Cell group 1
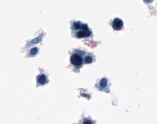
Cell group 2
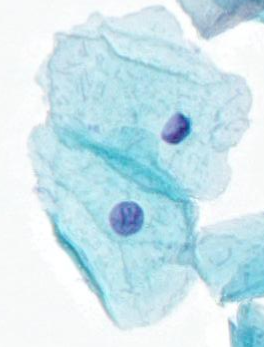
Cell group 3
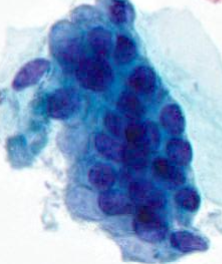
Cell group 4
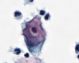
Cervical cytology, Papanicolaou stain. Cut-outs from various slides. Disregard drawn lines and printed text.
{"cell_group_1": "HSIL", "cell_group_2": "intermediate squamous cell(s)", "cell_group_3": "endocervical cell(s)", "cell_group_4": "squamous cell(s) with a perinuclear halo"}